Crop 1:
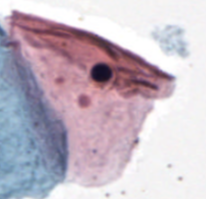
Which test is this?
Cervical cytology, Papanicolaou stain.
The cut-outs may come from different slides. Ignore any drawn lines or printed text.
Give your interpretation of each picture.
This shows superficial squamous cell(s).
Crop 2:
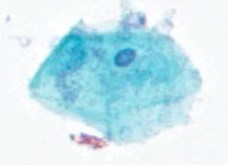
Seen here: superficial squamous cell(s) (category: normal cellular component).
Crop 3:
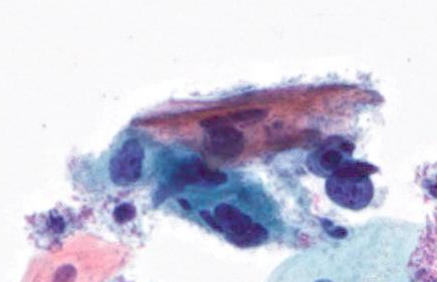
Seen here: low-grade squamous intraepithelial lesion (LSIL) (category: epithelial cell abnormality, squamous).